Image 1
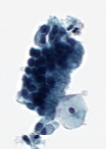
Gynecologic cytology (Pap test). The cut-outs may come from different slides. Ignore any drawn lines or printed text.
{"finding": "endocervical cell(s)", "category": "normal cellular component"}
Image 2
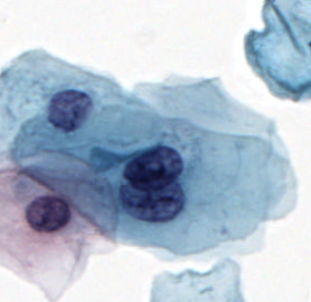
{"finding": "LSIL", "category": "epithelial cell abnormality, squamous"}
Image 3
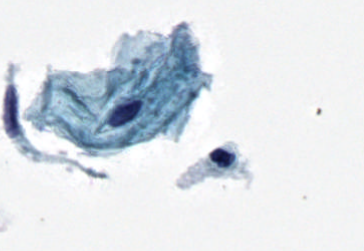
{"finding": "intermediate squamous cell(s)", "category": "normal cellular component"}
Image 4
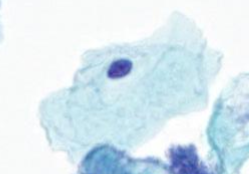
{"finding": "superficial squamous cell(s)", "category": "normal cellular component"}